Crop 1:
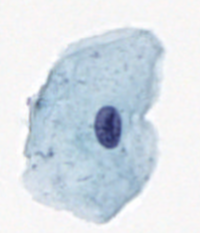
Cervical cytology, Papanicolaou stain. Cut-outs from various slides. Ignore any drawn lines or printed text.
Interpretation: intermediate squamous cell(s).
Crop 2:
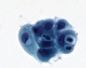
Seen here: high-grade squamous intraepithelial lesion (HSIL) (category: epithelial cell abnormality, squamous).
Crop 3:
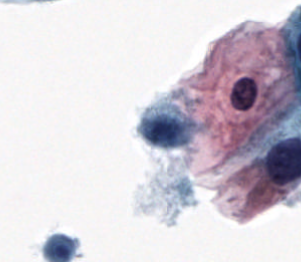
Seen here: Trichomonas vaginalis (category: organism).
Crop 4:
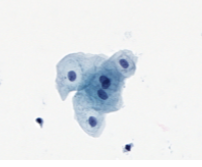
Seen here: intermediate squamous cell(s) (category: normal cellular component).
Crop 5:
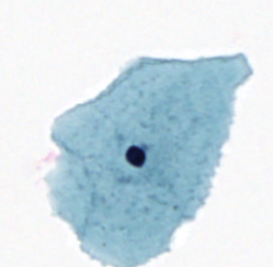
Read as superficial squamous cell(s).
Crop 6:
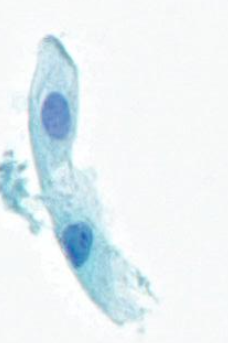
Interpretation: squamous metaplasia.
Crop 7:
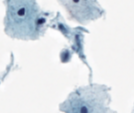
This shows Trichomonas vaginalis.
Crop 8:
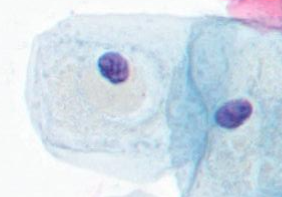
Intermediate squamous cell(s). Category: normal cellular component.